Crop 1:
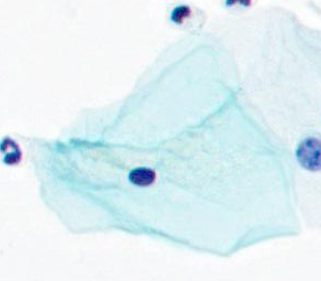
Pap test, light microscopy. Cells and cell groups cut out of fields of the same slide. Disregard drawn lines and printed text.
The finding here is superficial squamous cell(s).
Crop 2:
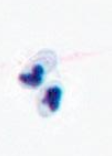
Read as neutrophil(s).
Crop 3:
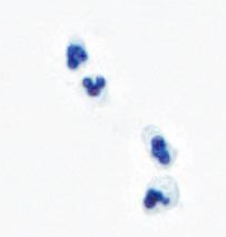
This shows neutrophil(s).